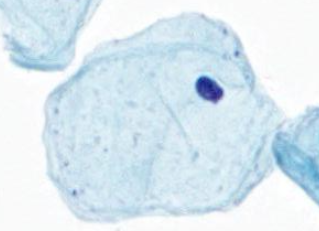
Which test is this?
Pap test, light microscopy.
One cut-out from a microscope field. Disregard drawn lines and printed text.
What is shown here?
Interpretation: superficial squamous cell(s).